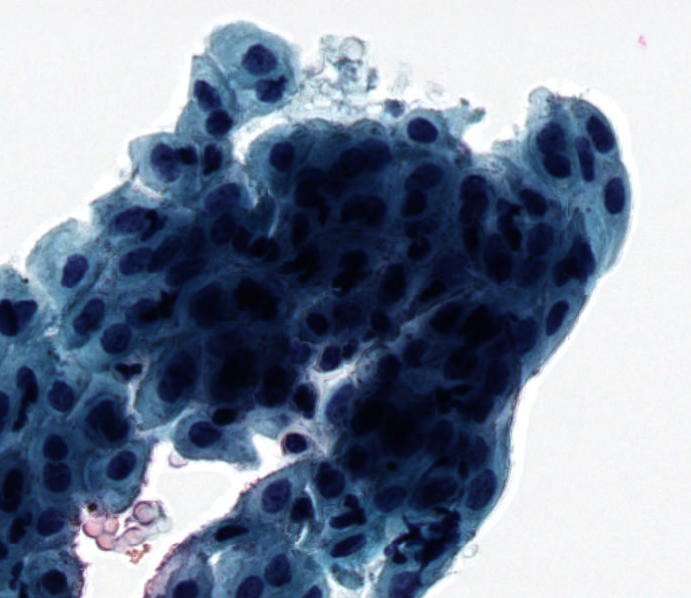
Cervical cytology, Papanicolaou stain.
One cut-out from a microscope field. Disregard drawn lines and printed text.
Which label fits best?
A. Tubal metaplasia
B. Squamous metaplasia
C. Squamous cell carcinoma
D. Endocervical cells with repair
B. Squamous metaplasia